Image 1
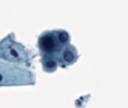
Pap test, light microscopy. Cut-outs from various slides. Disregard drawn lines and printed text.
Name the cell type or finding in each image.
Parabasal cell(s). Category: normal cellular component.
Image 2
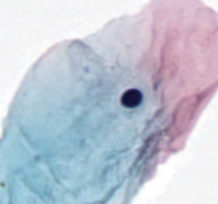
This shows superficial squamous cell(s).
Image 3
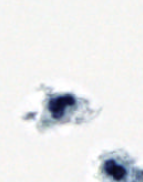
Interpretation: polymorphonuclear neutrophil(s).
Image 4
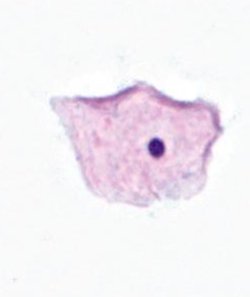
The finding here is superficial squamous cell(s).
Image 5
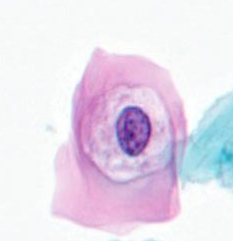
Interpretation: low-grade squamous intraepithelial lesion (LSIL).
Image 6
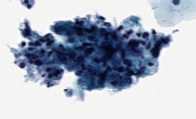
Read as polymorphonuclear neutrophil(s).
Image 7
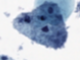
This shows Gardnerella vaginalis (shift in flora suggestive of bacterial vaginosis).
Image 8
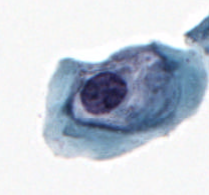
This shows low-grade squamous intraepithelial lesion (LSIL).